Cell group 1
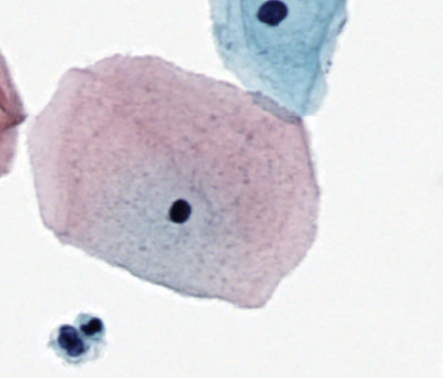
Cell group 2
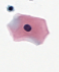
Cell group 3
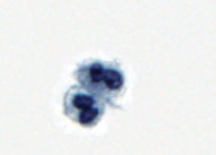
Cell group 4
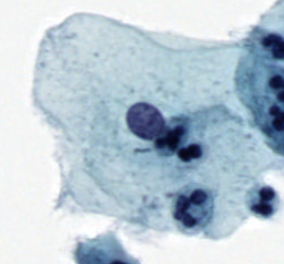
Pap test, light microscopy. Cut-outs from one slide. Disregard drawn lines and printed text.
Cell group 1: superficial squamous cell(s)
Cell group 2: superficial squamous cell(s)
Cell group 3: polymorphonuclear neutrophil(s)
Cell group 4: intermediate squamous cell(s)